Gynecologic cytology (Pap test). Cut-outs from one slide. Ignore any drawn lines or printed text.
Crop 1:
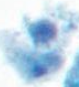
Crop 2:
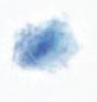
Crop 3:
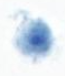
Crop 1: Trichomonas vaginalis
Crop 2: Trichomonas vaginalis
Crop 3: Trichomonas vaginalis